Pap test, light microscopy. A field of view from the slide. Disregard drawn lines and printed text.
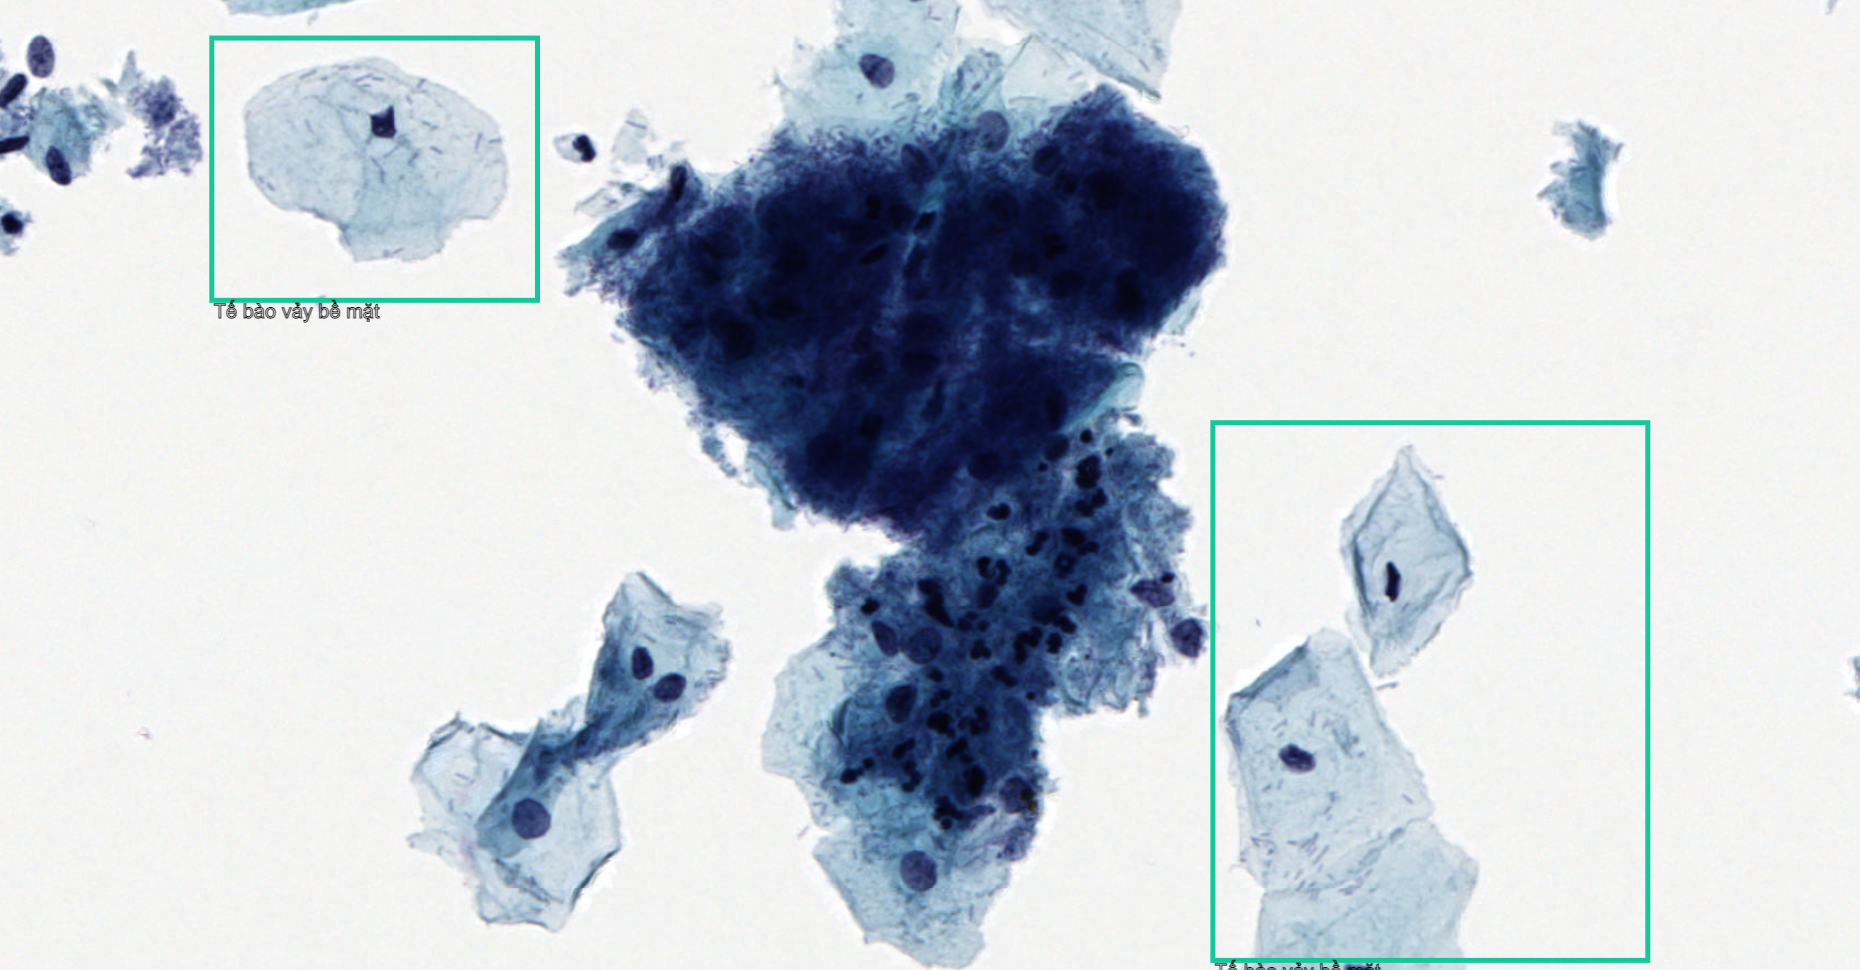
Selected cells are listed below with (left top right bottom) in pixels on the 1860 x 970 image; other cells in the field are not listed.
1. Superficial squamous cell(s): (212 38 538 300)
2. Intermediate squamous cell(s): (358 700 701 954)
3. Neutrophil(s): (542 112 614 184)
4. Intermediate squamous cell(s): (747 5 1034 158)
5. Superficial squamous cell(s): (1213 423 1648 960)